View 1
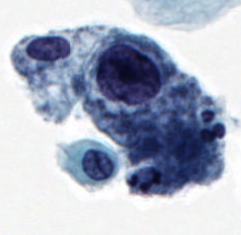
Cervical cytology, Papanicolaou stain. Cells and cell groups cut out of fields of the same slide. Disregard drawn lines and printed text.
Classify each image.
HSIL. Category: epithelial cell abnormality, squamous.
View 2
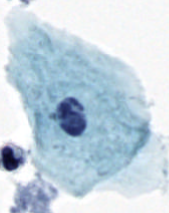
Seen here: intermediate squamous cell(s) (category: normal cellular component).
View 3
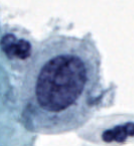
Interpretation: atypical squamous cells, cannot exclude HSIL (ASC-H).
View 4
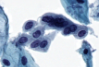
Parabasal cell(s).